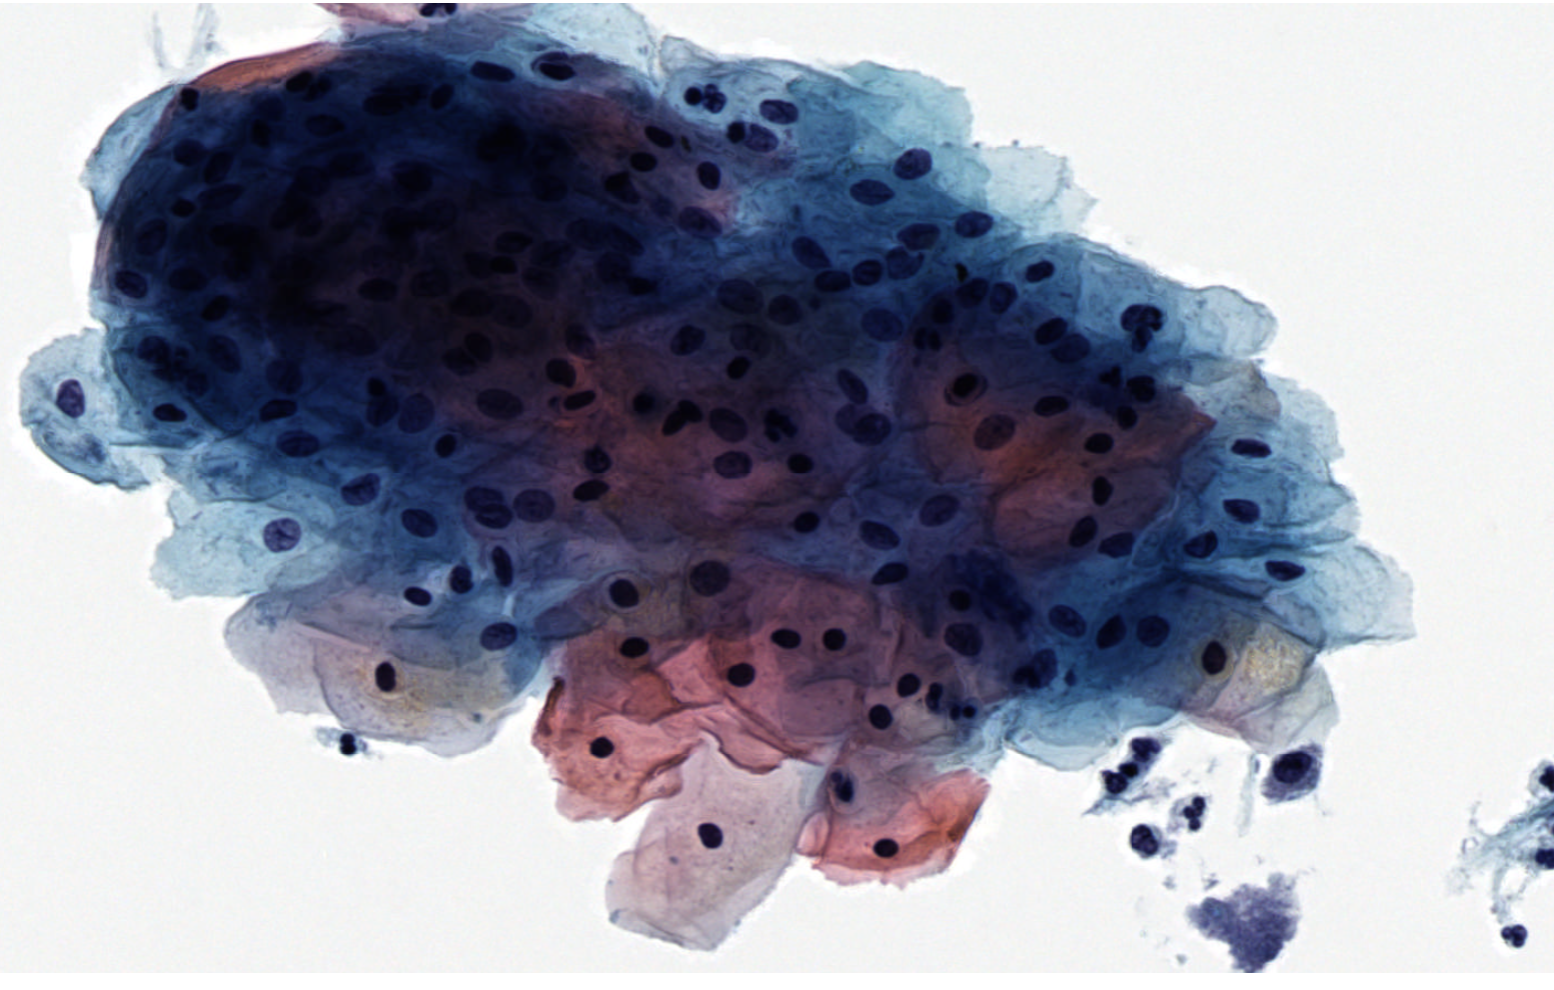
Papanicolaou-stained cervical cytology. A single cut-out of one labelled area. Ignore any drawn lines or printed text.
The finding here is intermediate squamous cell(s).